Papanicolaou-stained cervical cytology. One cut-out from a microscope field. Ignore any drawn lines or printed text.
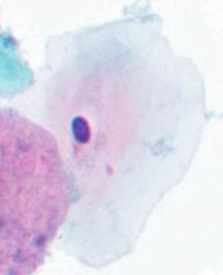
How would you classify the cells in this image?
The finding here is superficial squamous cell(s).